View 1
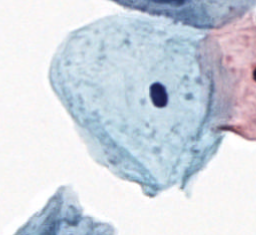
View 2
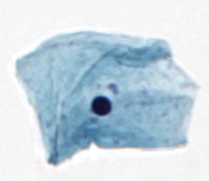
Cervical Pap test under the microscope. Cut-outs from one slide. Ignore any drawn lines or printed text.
View 1: superficial squamous cell(s)
View 2: superficial squamous cell(s)